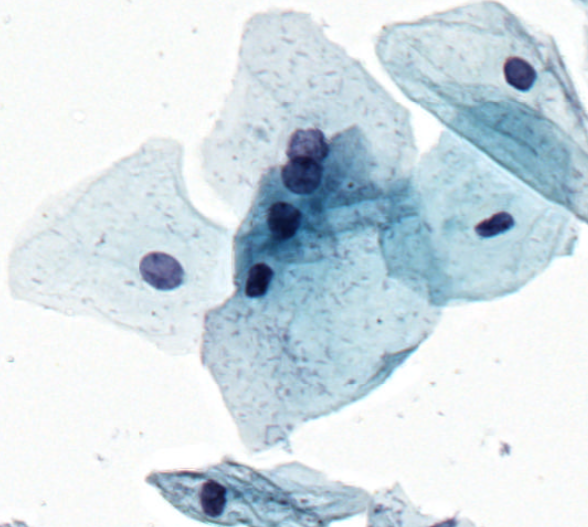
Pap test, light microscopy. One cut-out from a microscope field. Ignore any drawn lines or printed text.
Finding: intermediate squamous cell(s)
Category: normal cellular component